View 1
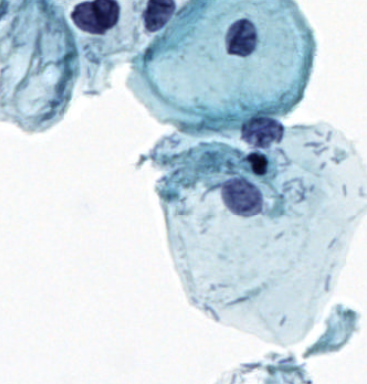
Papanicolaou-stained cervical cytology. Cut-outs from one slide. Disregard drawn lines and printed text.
Finding: intermediate squamous cell(s)
Category: normal cellular component
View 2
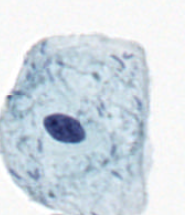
Finding: intermediate squamous cell(s)
Category: normal cellular component
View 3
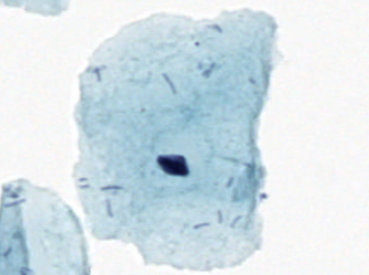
Finding: superficial squamous cell(s)
Category: normal cellular component